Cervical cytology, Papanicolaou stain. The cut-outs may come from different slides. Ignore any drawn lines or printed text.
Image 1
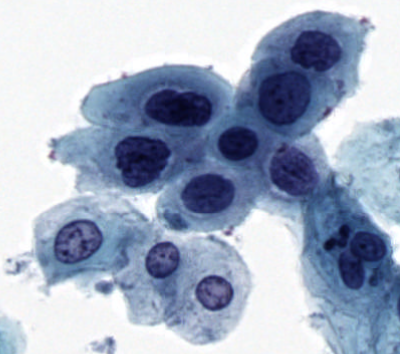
This shows HSIL.
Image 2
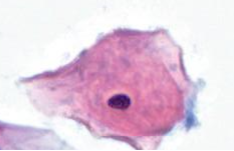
Superficial squamous cell(s).
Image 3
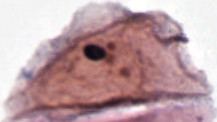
Interpretation: superficial squamous cell(s).
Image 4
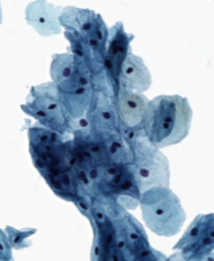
Intermediate squamous cell(s).